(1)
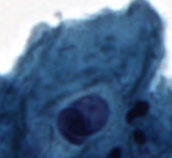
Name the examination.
Gynecologic cytology (Pap test).
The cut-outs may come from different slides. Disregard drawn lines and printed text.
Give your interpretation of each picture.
The finding here is ASC-US.
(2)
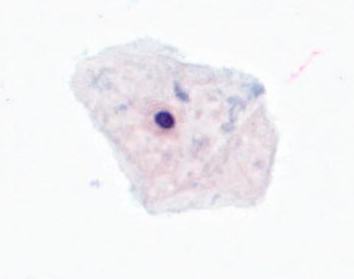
Seen here: superficial squamous cell(s) (category: normal cellular component).
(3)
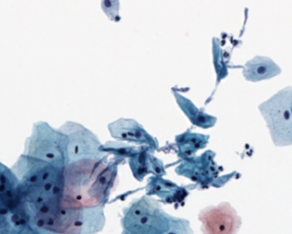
Interpretation: Candida spp.
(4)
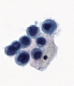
Interpretation: high-grade squamous intraepithelial lesion (HSIL).